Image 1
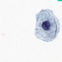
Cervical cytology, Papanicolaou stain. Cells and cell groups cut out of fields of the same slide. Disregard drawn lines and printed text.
Finding: parabasal cell(s)
Category: normal cellular component
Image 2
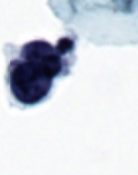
Finding: ASC-H
Category: epithelial cell abnormality, squamous
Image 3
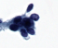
Finding: high-grade squamous intraepithelial lesion (HSIL)
Category: epithelial cell abnormality, squamous
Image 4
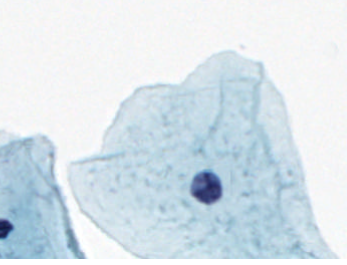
Finding: intermediate squamous cell(s)
Category: normal cellular component
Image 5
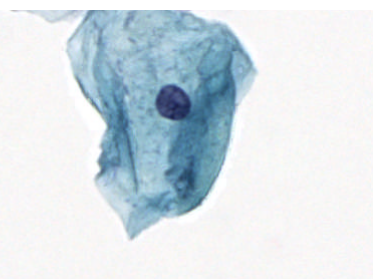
Finding: intermediate squamous cell(s)
Category: normal cellular component
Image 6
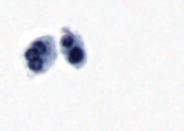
Finding: neutrophil(s)
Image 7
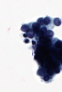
Finding: high-grade squamous intraepithelial lesion (HSIL)
Category: epithelial cell abnormality, squamous
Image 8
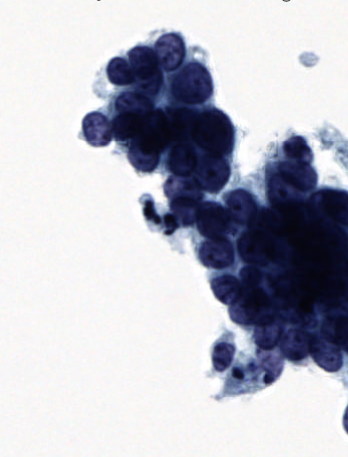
Finding: ASC-H
Category: epithelial cell abnormality, squamous